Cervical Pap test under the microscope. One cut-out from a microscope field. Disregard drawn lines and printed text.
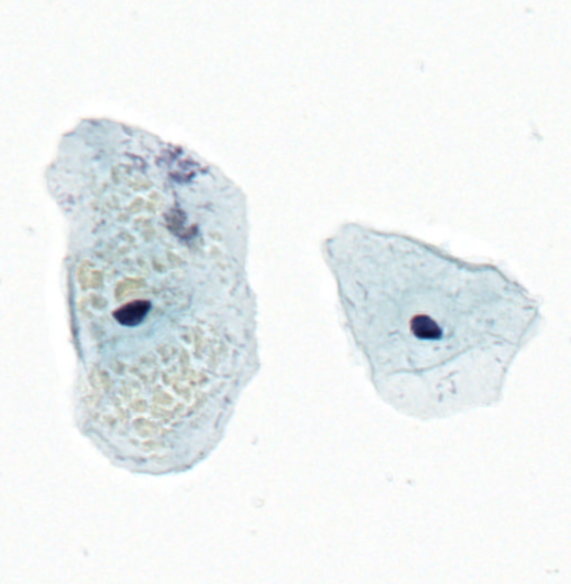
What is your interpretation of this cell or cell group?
Superficial squamous cell(s).